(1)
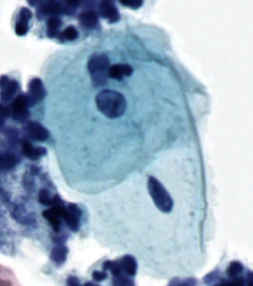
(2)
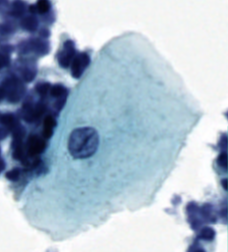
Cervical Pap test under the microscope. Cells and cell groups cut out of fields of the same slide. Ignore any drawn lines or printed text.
Image 1: intermediate squamous cell(s)
Image 2: intermediate squamous cell(s)